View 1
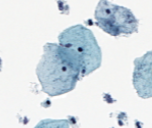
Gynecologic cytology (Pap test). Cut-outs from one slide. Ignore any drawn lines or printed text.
Seen here: superficial squamous cell(s) (category: normal cellular component).
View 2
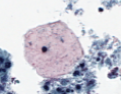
Superficial squamous cell(s). Category: normal cellular component.
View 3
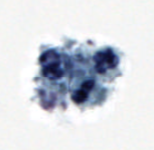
This shows neutrophil(s).
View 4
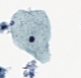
Intermediate squamous cell(s).